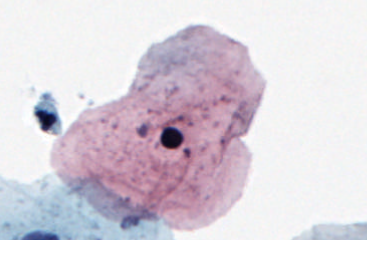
Gynecologic cytology (Pap test).
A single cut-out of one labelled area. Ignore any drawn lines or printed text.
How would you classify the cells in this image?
Read as superficial squamous cell(s).